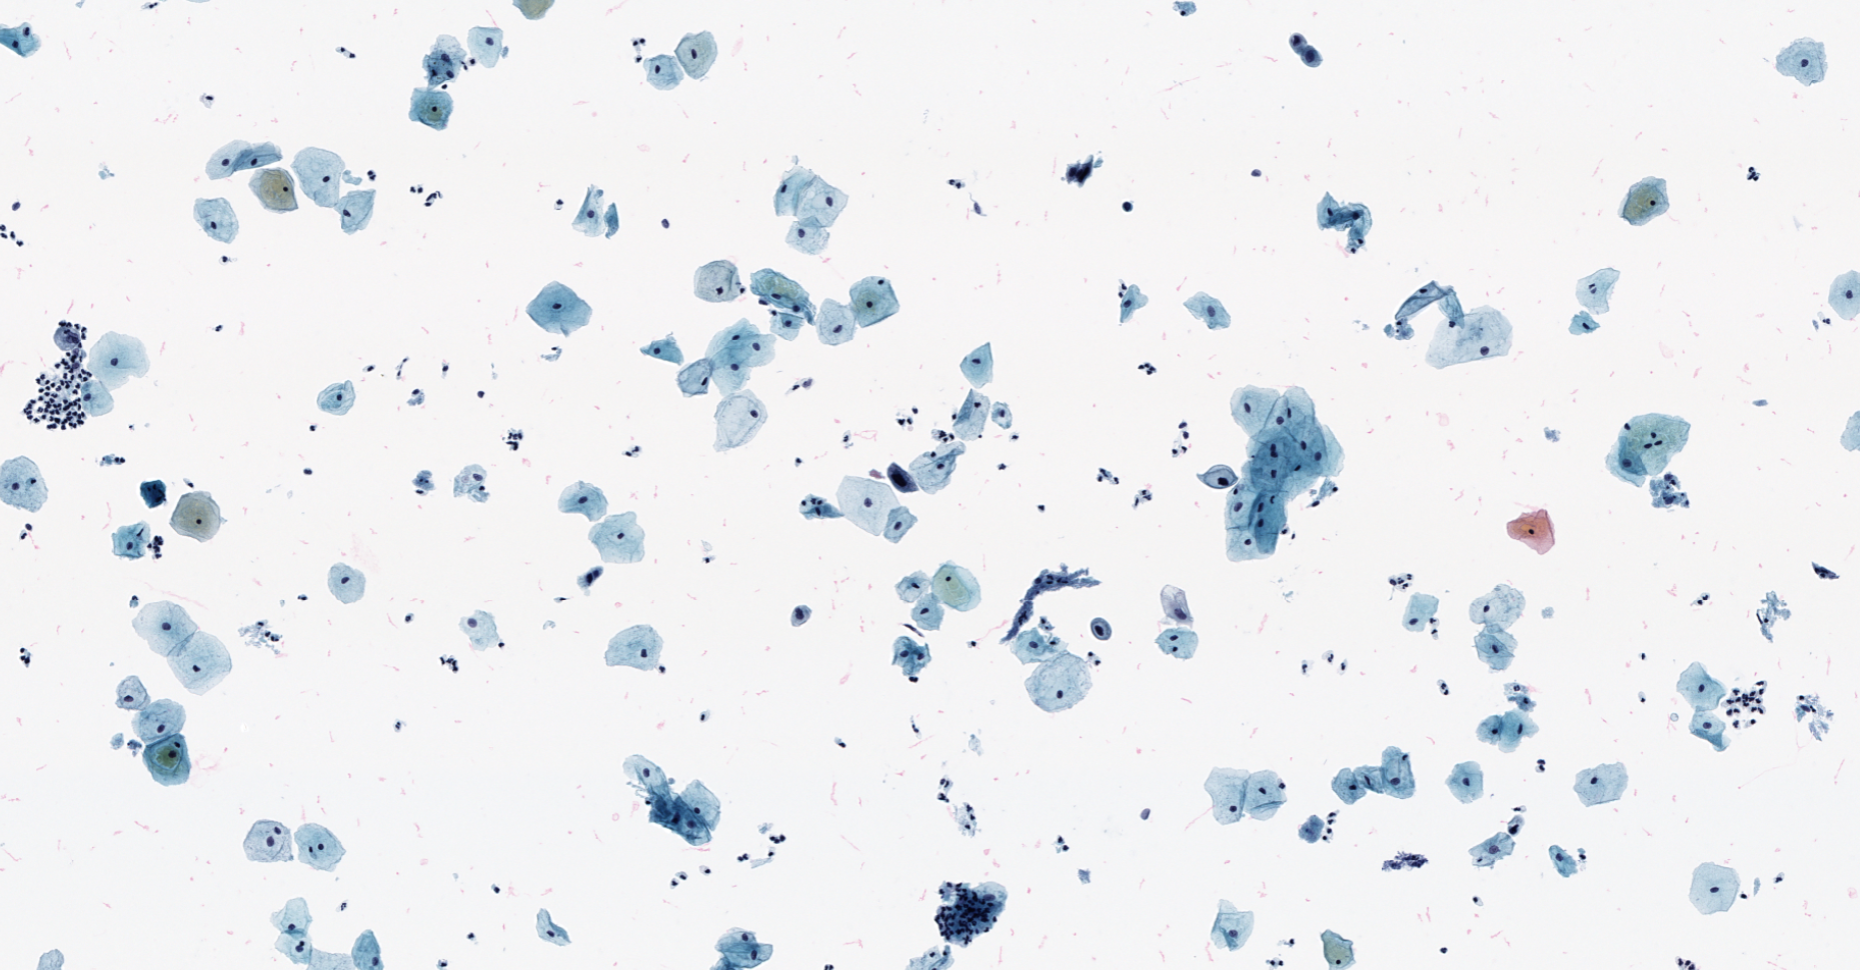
Pap test, light microscopy.
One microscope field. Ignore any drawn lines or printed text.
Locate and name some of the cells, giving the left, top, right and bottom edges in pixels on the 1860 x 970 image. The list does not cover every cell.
Atypical squamous cells, cannot exclude HSIL (ASC-H) at left=568, top=565, right=629, bottom=599
HSIL at left=850, top=429, right=953, bottom=534
Atypical squamous cells, cannot exclude HSIL (ASC-H) at left=1078, top=613, right=1122, bottom=650
Pregnancy-associated change at left=1605, top=169, right=1694, bottom=239